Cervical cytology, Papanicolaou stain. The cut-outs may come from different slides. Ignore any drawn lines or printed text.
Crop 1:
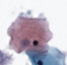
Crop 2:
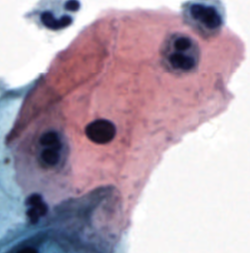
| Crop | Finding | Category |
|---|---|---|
| 1 | superficial squamous cell(s) | normal cellular component |
| 2 | superficial squamous cell(s) | normal cellular component |